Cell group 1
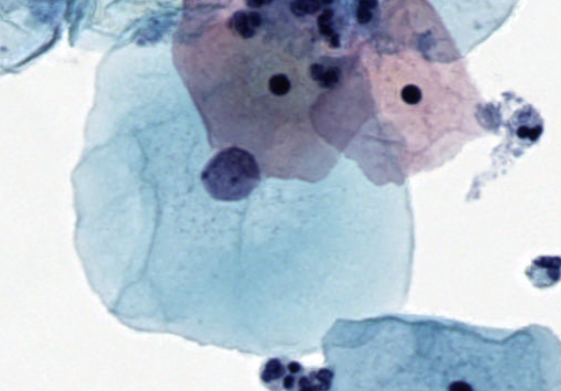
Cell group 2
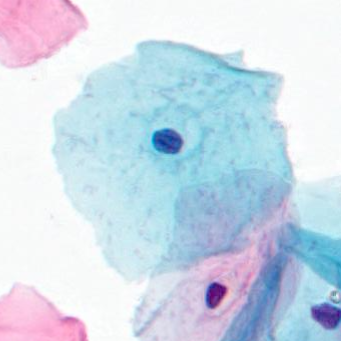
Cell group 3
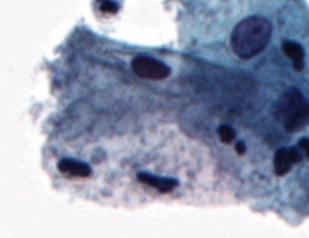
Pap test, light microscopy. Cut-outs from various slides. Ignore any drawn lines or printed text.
Cell group 1: intermediate squamous cell(s)
Cell group 2: intermediate squamous cell(s)
Cell group 3: shift in flora suggestive of bacterial vaginosis